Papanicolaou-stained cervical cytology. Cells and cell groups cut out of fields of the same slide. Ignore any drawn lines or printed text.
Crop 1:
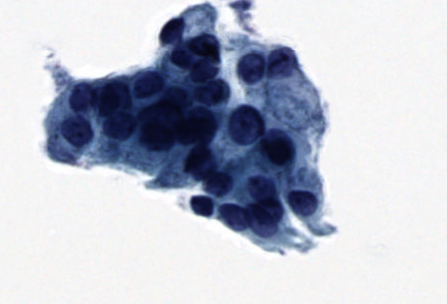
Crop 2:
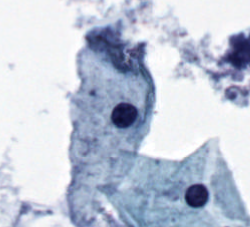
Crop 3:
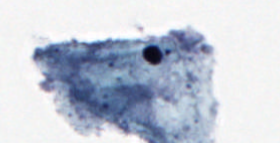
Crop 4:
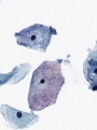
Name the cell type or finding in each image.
Crop 1: endocervical cell(s)
Crop 2: intermediate squamous cell(s)
Crop 3: Gardnerella vaginalis (shift in flora suggestive of bacterial vaginosis)
Crop 4: Gardnerella vaginalis (shift in flora suggestive of bacterial vaginosis)